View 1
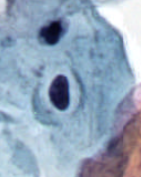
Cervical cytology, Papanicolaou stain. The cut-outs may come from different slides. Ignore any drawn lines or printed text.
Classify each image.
Read as intermediate squamous cell(s).
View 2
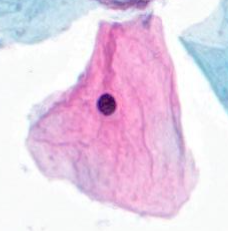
Seen here: superficial squamous cell(s) (category: normal cellular component).
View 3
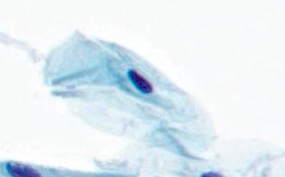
This shows superficial squamous cell(s).
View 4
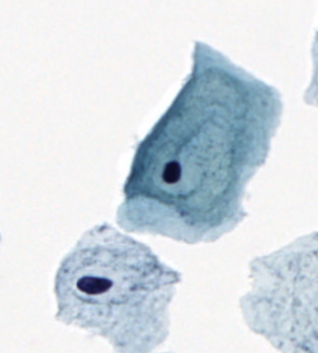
Read as superficial squamous cell(s).
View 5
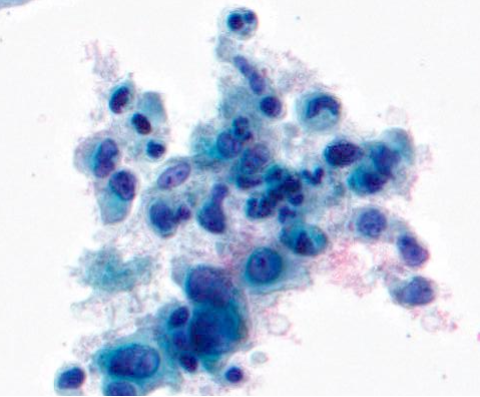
This shows HSIL.